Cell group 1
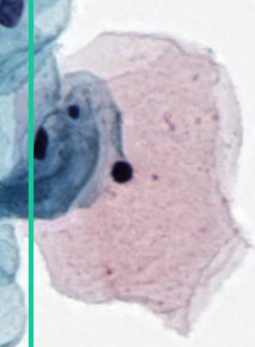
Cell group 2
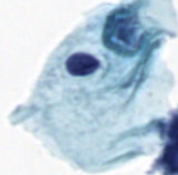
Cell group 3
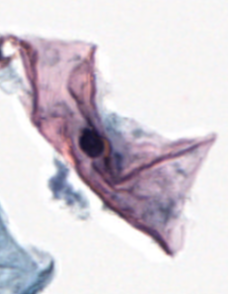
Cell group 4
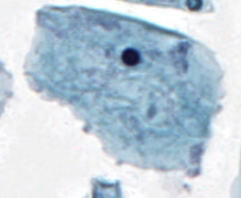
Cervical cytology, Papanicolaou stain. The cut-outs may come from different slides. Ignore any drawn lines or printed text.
{"cell_group_1": "superficial squamous cell(s)", "cell_group_2": "superficial squamous cell(s)", "cell_group_3": "superficial squamous cell(s)", "cell_group_4": "superficial squamous cell(s)"}